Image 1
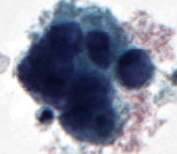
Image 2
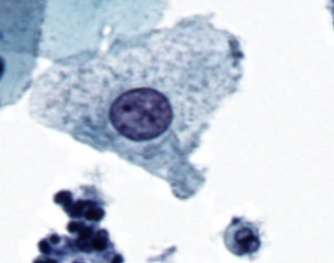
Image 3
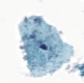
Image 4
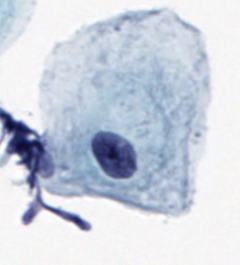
Cervical cytology, Papanicolaou stain.
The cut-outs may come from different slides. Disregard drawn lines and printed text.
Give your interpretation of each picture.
Image 1: atypical glandular cells, NOS
Image 2: atypical squamous cells of undetermined significance (ASC-US)
Image 3: shift in flora suggestive of bacterial vaginosis
Image 4: intermediate squamous cell(s)